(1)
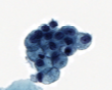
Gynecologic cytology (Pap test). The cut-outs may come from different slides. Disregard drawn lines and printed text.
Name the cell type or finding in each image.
Seen here: endocervical glandular cell(s) (category: normal cellular component).
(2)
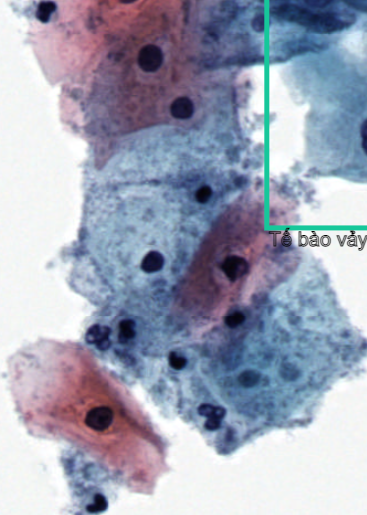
This shows shift in flora suggestive of bacterial vaginosis.
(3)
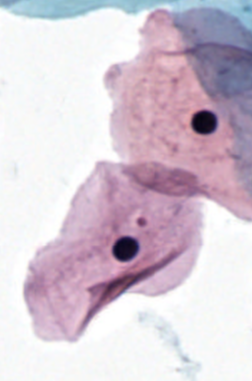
Superficial squamous cell(s). Category: normal cellular component.
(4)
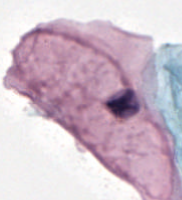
Interpretation: superficial squamous cell(s).
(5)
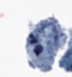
Interpretation: shift in flora suggestive of bacterial vaginosis.
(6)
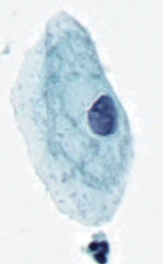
This shows intermediate squamous cell(s).